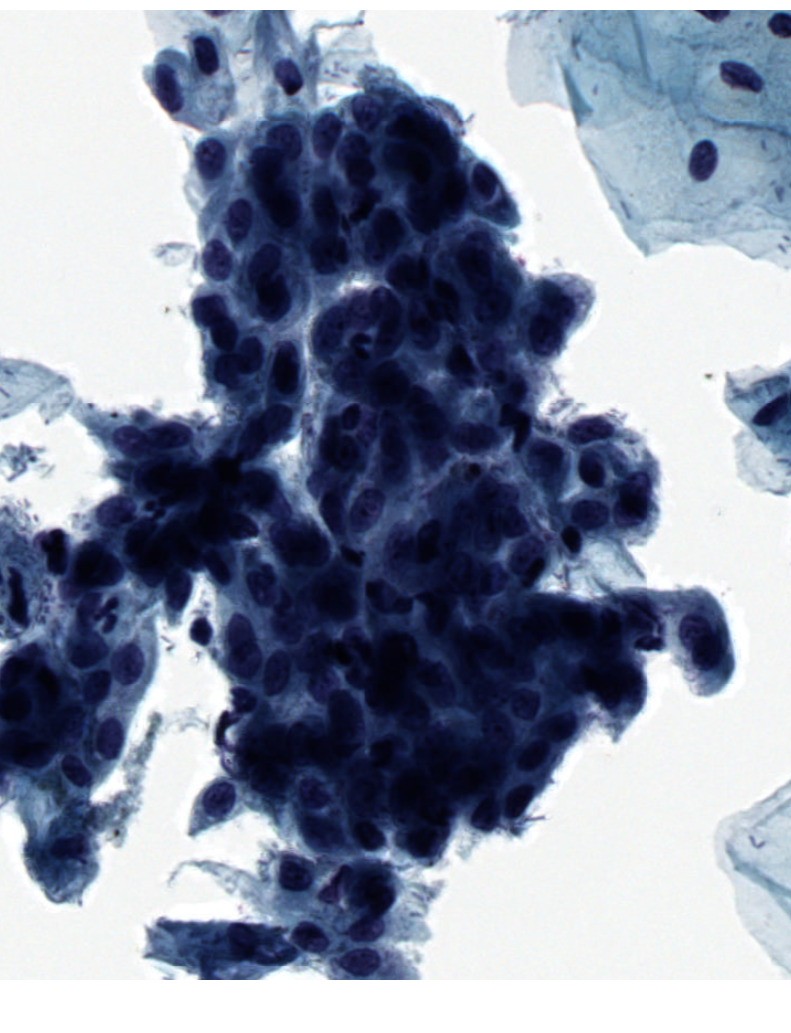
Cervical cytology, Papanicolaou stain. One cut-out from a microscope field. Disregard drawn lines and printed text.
The finding here is endocervical glandular cell(s).